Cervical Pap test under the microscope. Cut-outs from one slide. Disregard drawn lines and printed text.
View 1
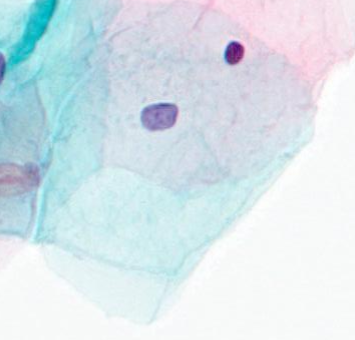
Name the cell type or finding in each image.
Seen here: intermediate squamous cell(s) (category: normal cellular component).
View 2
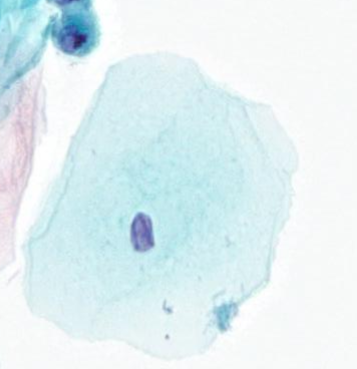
Intermediate squamous cell(s).